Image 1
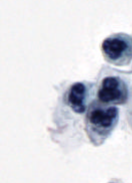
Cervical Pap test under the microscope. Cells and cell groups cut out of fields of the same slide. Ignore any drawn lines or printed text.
Polymorphonuclear neutrophil(s).
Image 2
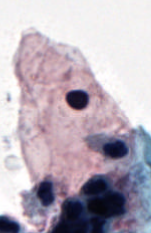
The finding here is superficial squamous cell(s).